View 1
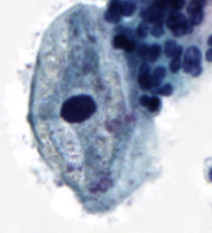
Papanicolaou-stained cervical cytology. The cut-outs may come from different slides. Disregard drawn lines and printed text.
Interpretation: intermediate squamous cell(s).
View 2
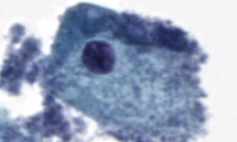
Gardnerella vaginalis.
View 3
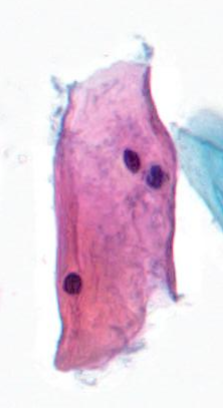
Interpretation: superficial squamous cell(s).
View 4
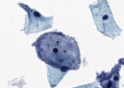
Gardnerella vaginalis.
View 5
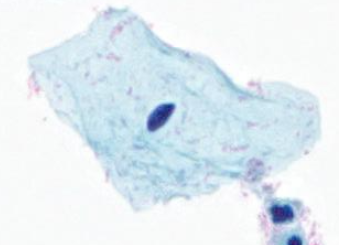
Seen here: superficial squamous cell(s) (category: normal cellular component).
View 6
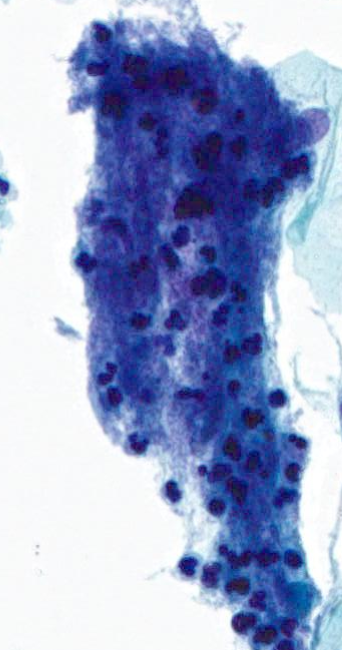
Read as polymorphonuclear neutrophil(s).